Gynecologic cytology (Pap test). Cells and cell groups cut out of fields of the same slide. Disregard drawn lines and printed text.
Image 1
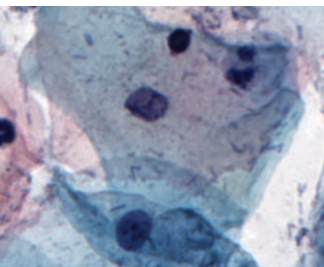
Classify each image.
Read as intermediate squamous cell(s).
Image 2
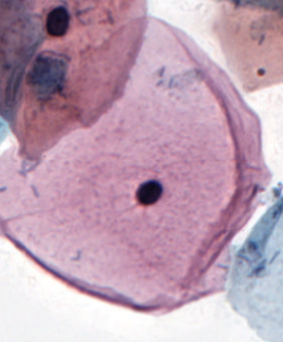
Interpretation: superficial squamous cell(s).